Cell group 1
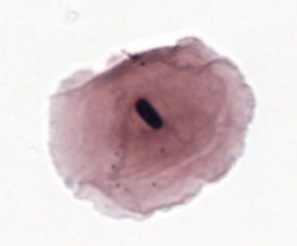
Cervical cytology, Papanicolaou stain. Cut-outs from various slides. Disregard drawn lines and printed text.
{"finding": "superficial squamous cell(s)", "category": "normal cellular component"}
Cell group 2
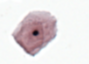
{"finding": "superficial squamous cell(s)", "category": "normal cellular component"}
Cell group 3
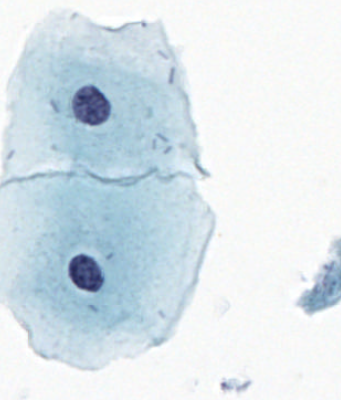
{"finding": "intermediate squamous cell(s)", "category": "normal cellular component"}
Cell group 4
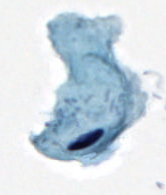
{"finding": "intermediate squamous cell(s)", "category": "normal cellular component"}
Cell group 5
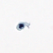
{"finding": "neutrophil(s)"}
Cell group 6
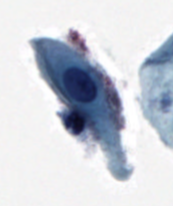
{"finding": "squamous metaplasia", "category": "non-neoplastic finding"}
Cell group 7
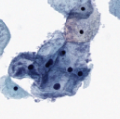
{"finding": "Gardnerella vaginalis", "category": "organism"}
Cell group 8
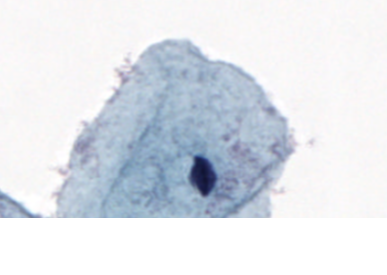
{"finding": "superficial squamous cell(s)", "category": "normal cellular component"}